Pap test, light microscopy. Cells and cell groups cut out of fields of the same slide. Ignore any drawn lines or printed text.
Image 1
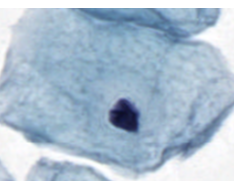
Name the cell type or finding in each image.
This shows superficial squamous cell(s).
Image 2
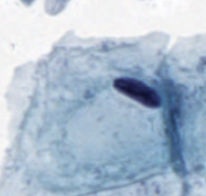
Seen here: superficial squamous cell(s) (category: normal cellular component).
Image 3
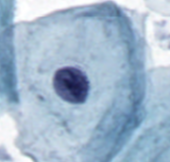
Seen here: intermediate squamous cell(s) (category: normal cellular component).
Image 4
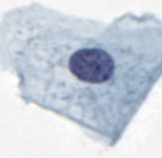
This shows intermediate squamous cell(s).
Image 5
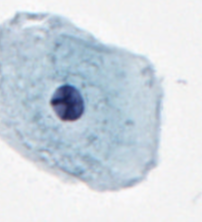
Read as intermediate squamous cell(s).